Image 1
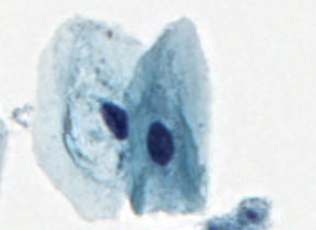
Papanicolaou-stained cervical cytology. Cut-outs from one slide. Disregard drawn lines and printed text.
The finding here is intermediate squamous cell(s).
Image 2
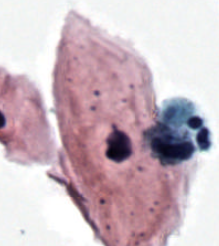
Seen here: superficial squamous cell(s) (category: normal cellular component).
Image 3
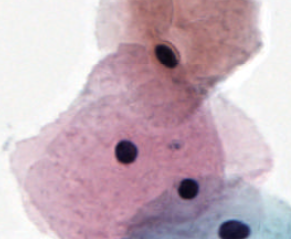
Read as superficial squamous cell(s).